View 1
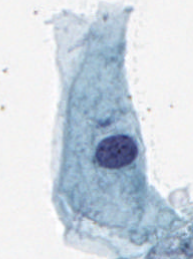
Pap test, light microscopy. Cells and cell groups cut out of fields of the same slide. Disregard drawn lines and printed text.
{"finding": "intermediate squamous cell(s)", "category": "normal cellular component"}
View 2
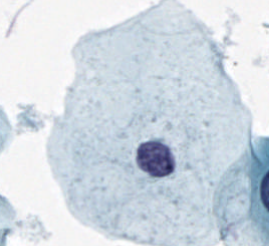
{"finding": "intermediate squamous cell(s)", "category": "normal cellular component"}
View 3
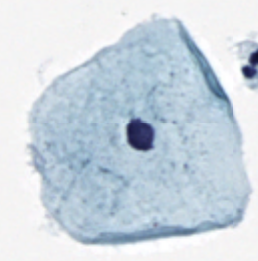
{"finding": "superficial squamous cell(s)", "category": "normal cellular component"}
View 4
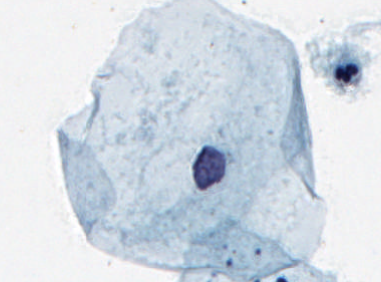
{"finding": "intermediate squamous cell(s)", "category": "normal cellular component"}
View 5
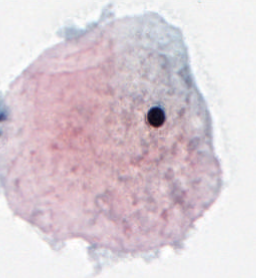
{"finding": "superficial squamous cell(s)", "category": "normal cellular component"}
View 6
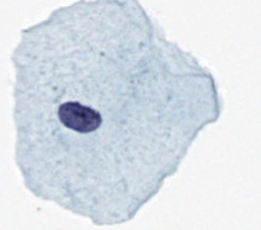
{"finding": "intermediate squamous cell(s)", "category": "normal cellular component"}